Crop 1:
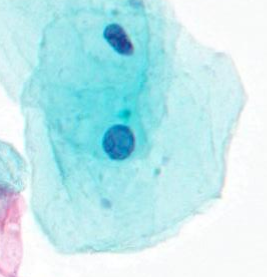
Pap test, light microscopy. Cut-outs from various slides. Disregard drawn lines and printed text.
{"finding": "intermediate squamous cell(s)", "category": "normal cellular component"}
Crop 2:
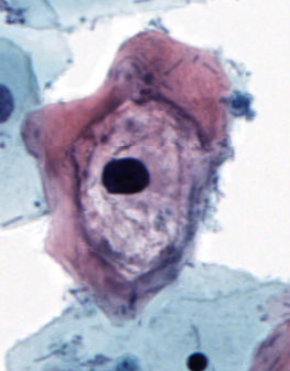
{"finding": "LSIL", "category": "epithelial cell abnormality, squamous"}
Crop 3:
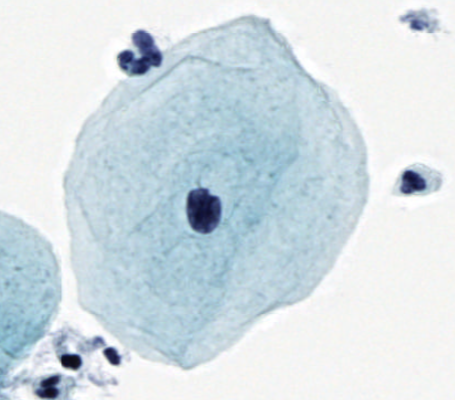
{"finding": "intermediate squamous cell(s)", "category": "normal cellular component"}